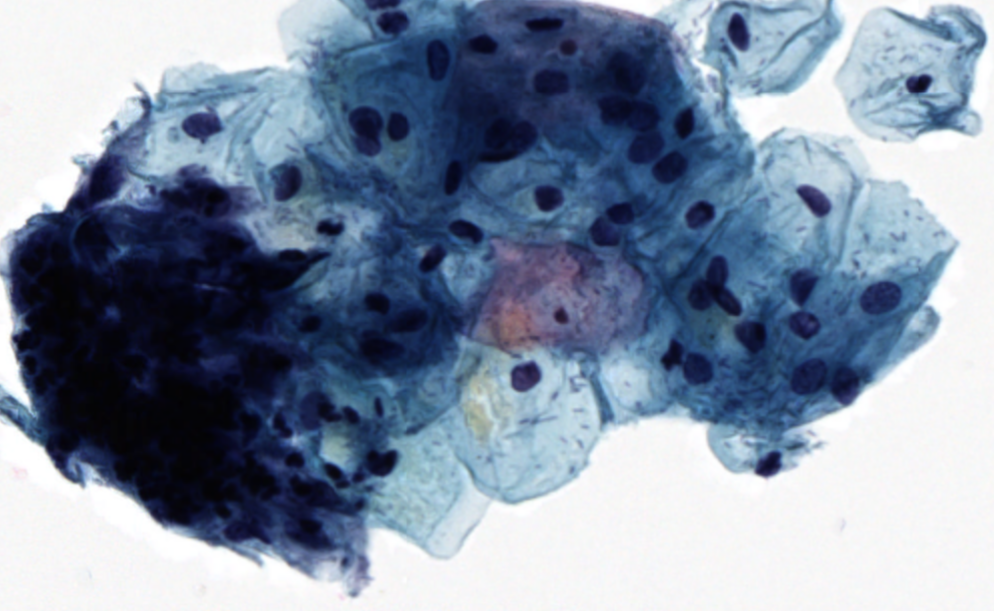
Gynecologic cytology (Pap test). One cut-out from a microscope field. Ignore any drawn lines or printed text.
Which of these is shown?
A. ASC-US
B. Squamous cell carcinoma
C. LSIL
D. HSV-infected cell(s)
A. ASC-US